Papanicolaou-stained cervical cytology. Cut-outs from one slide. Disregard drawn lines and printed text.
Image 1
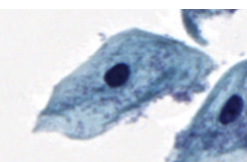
This shows intermediate squamous cell(s).
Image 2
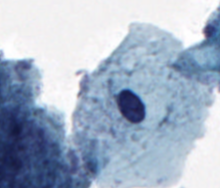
Read as intermediate squamous cell(s).
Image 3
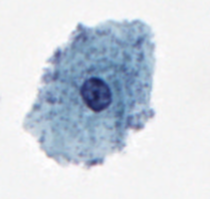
Read as intermediate squamous cell(s).